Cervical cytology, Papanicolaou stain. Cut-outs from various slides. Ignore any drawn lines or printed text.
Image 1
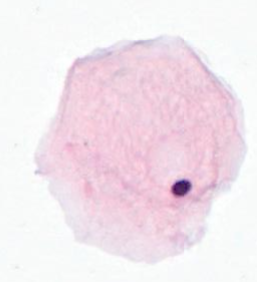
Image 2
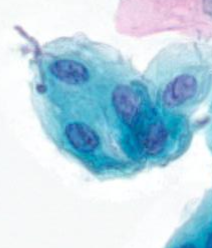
{"image_1": "superficial squamous cell(s)", "image_2": "Candida spp."}